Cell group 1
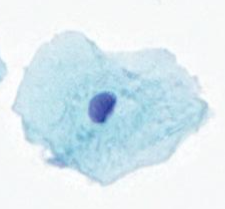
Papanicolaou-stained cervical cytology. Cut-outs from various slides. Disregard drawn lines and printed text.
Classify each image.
This shows intermediate squamous cell(s).
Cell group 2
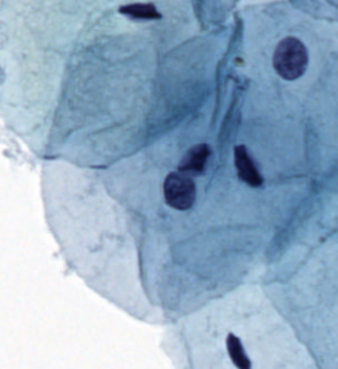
The finding here is intermediate squamous cell(s).
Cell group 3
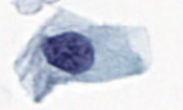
Seen here: low-grade squamous intraepithelial lesion (LSIL) (category: epithelial cell abnormality, squamous).
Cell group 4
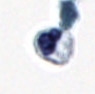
Neutrophil(s).
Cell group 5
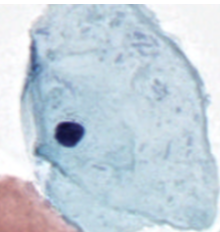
Interpretation: superficial squamous cell(s).
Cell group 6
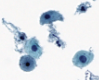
The finding here is parabasal cell(s).
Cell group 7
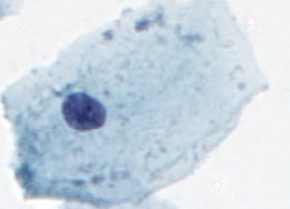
Read as intermediate squamous cell(s).
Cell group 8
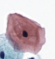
The finding here is superficial squamous cell(s).